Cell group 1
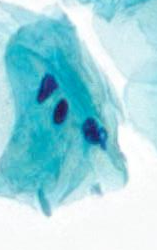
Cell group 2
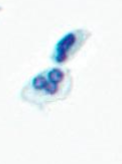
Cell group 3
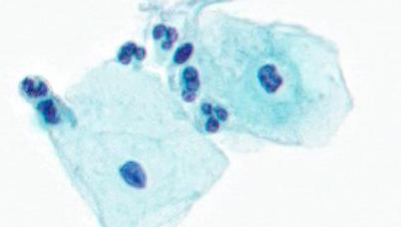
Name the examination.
Gynecologic cytology (Pap test).
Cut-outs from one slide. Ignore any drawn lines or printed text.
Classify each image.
Cell group 1: superficial squamous cell(s)
Cell group 2: neutrophil(s)
Cell group 3: intermediate squamous cell(s)